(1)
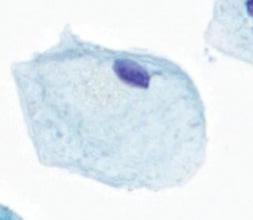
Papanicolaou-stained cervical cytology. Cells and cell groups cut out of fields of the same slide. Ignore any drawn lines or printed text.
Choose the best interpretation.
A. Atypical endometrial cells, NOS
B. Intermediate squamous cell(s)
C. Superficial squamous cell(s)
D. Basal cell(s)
B. Intermediate squamous cell(s)
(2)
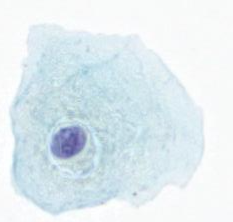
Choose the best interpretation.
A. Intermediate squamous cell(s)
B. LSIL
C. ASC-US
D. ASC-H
A. Intermediate squamous cell(s)
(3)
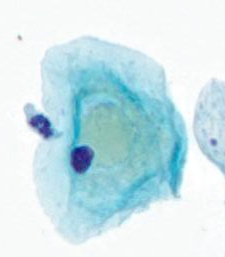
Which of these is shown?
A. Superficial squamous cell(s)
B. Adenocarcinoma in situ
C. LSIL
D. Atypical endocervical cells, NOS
A. Superficial squamous cell(s)